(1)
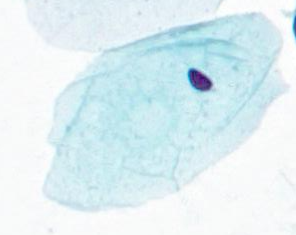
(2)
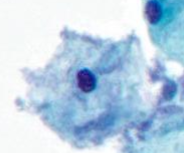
Cervical Pap test under the microscope.
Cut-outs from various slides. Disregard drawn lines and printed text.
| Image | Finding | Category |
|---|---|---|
| 1 | superficial squamous cell(s) | normal cellular component |
| 2 | shift in flora suggestive of bacterial vaginosis | organism |